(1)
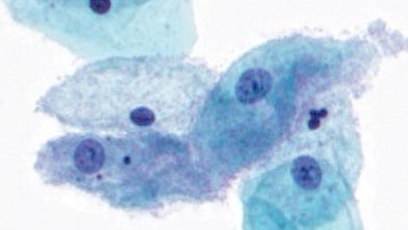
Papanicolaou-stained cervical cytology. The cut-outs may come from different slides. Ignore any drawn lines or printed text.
Finding: Gardnerella vaginalis (shift in flora suggestive of bacterial vaginosis)
Category: organism
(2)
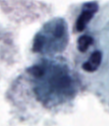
Finding: Trichomonas vaginalis
Category: organism
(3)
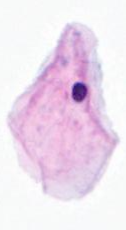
Finding: superficial squamous cell(s)
Category: normal cellular component
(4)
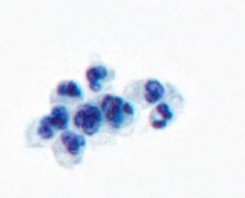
Finding: neutrophil(s)
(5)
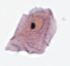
Finding: superficial squamous cell(s)
Category: normal cellular component
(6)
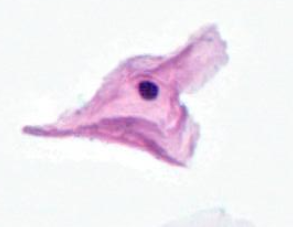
Finding: superficial squamous cell(s)
Category: normal cellular component